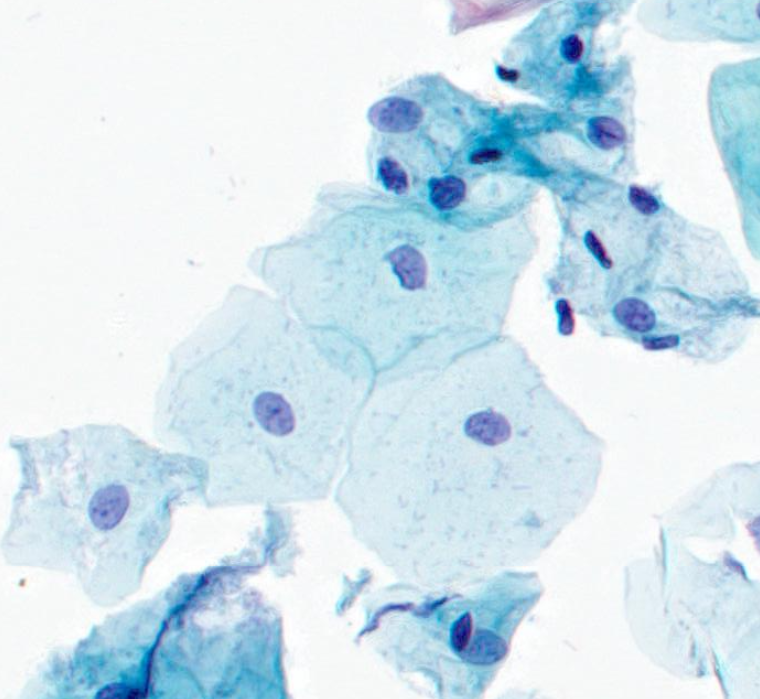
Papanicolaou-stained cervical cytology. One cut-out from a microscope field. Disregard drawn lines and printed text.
Finding: intermediate squamous cell(s)
Category: normal cellular component